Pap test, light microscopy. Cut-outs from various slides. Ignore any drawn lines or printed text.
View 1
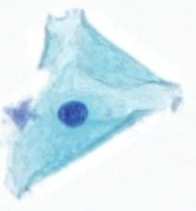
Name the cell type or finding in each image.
Read as intermediate squamous cell(s).
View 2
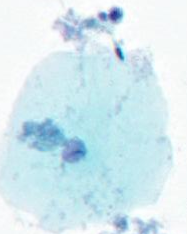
Superficial squamous cell(s). Category: normal cellular component.
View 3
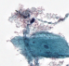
This shows Candida spp.
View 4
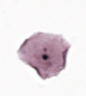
The finding here is superficial squamous cell(s).
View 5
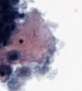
Read as superficial squamous cell(s).